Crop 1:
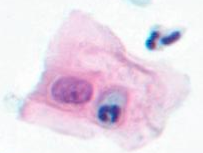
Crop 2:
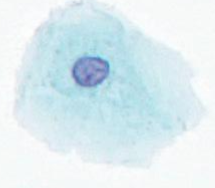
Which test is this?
Pap test, light microscopy.
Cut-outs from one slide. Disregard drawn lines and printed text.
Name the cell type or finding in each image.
Crop 1: keratotic change
Crop 2: intermediate squamous cell(s)